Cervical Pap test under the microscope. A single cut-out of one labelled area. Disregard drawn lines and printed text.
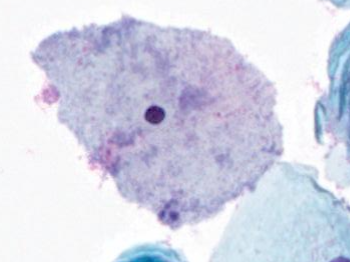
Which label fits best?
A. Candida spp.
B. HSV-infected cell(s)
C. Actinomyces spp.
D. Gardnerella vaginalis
D. Gardnerella vaginalis